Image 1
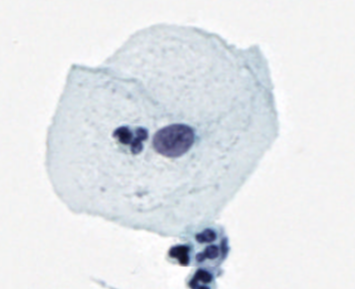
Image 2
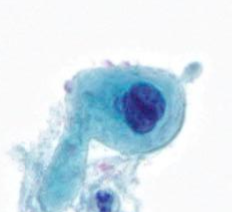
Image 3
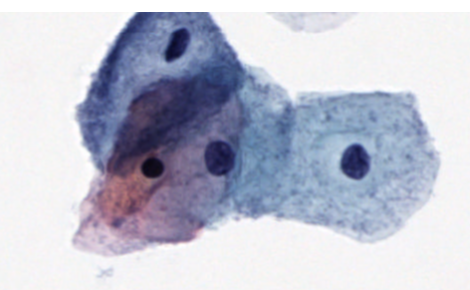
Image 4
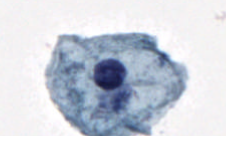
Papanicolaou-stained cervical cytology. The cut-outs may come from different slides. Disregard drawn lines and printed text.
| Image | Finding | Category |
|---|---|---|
| 1 | intermediate squamous cell(s) | normal cellular component |
| 2 | low-grade squamous intraepithelial lesion (LSIL) | epithelial cell abnormality, squamous |
| 3 | superficial squamous cell(s) | normal cellular component |
| 4 | squamous cell(s) with repair | non-neoplastic finding |